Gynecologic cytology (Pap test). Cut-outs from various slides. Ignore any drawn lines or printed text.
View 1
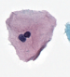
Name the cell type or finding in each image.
This shows superficial squamous cell(s).
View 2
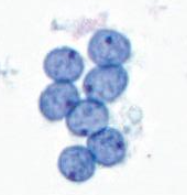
Interpretation: endometrial cells.
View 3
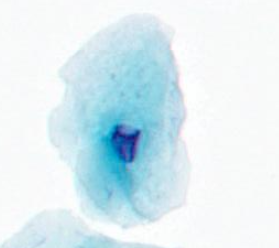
Intermediate squamous cell(s). Category: normal cellular component.
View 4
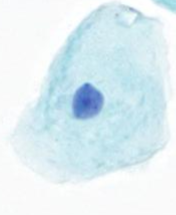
Intermediate squamous cell(s). Category: normal cellular component.